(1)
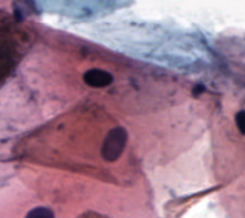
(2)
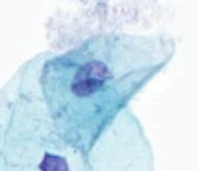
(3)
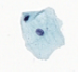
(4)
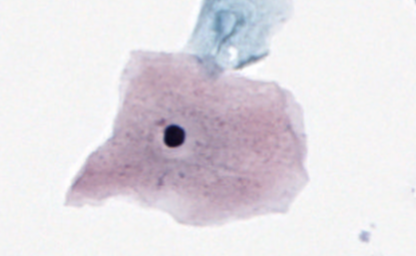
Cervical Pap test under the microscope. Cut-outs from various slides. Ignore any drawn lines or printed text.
Image 1: superficial squamous cell(s)
Image 2: intermediate squamous cell(s)
Image 3: intermediate squamous cell(s)
Image 4: superficial squamous cell(s)